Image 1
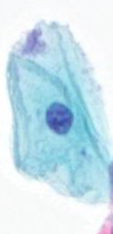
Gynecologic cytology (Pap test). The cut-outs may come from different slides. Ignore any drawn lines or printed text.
The finding here is intermediate squamous cell(s).
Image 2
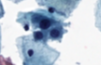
Seen here: squamous metaplasia (category: non-neoplastic finding).